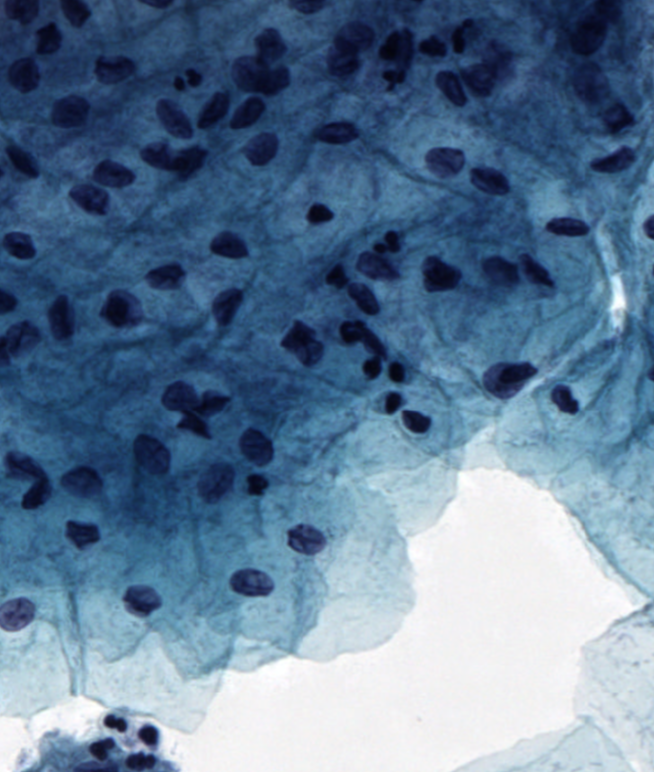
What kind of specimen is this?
Papanicolaou-stained cervical cytology.
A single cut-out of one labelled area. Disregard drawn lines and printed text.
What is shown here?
Interpretation: intermediate squamous cell(s).